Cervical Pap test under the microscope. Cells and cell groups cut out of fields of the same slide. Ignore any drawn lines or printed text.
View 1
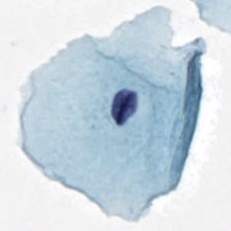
Intermediate squamous cell(s).
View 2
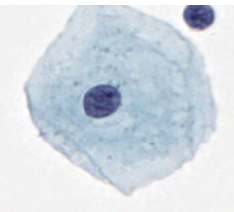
Interpretation: intermediate squamous cell(s).
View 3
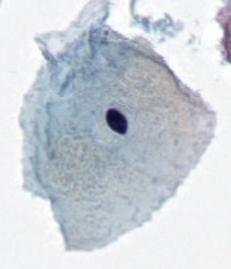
The finding here is superficial squamous cell(s).
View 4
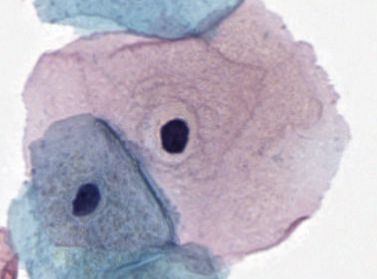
This shows superficial squamous cell(s).
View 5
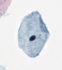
Intermediate squamous cell(s).
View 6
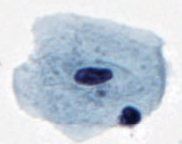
Intermediate squamous cell(s). Category: normal cellular component.
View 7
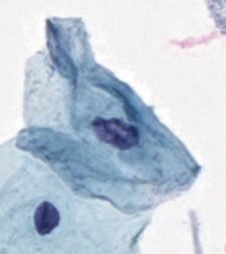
The finding here is intermediate squamous cell(s).
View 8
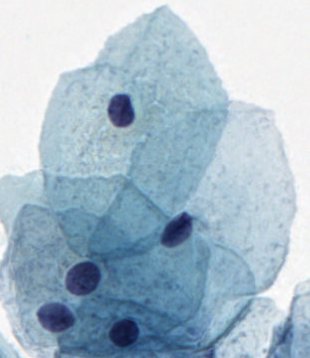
Intermediate squamous cell(s).